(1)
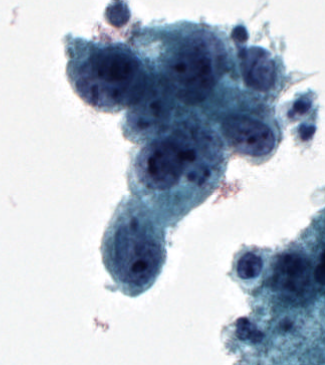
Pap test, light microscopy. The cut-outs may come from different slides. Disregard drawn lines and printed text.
{"finding": "HSIL", "category": "epithelial cell abnormality, squamous"}
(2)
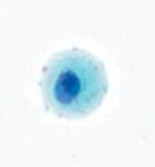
{"finding": "squamous metaplasia", "category": "non-neoplastic finding"}
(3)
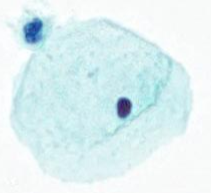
{"finding": "superficial squamous cell(s)", "category": "normal cellular component"}
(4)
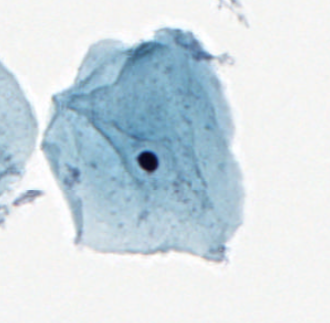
{"finding": "superficial squamous cell(s)", "category": "normal cellular component"}
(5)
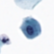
{"finding": "squamous metaplasia", "category": "non-neoplastic finding"}
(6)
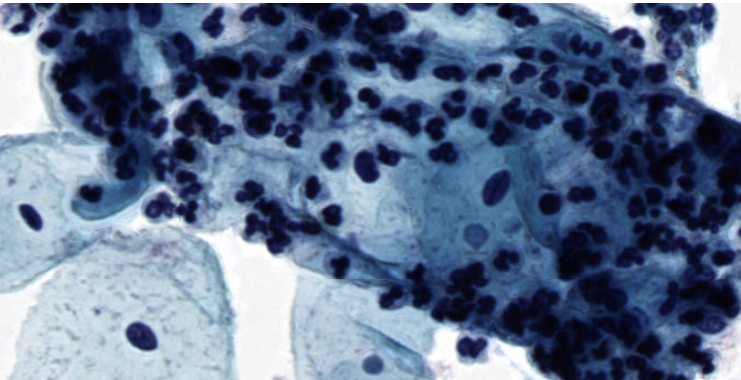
{"finding": "neutrophil(s)"}